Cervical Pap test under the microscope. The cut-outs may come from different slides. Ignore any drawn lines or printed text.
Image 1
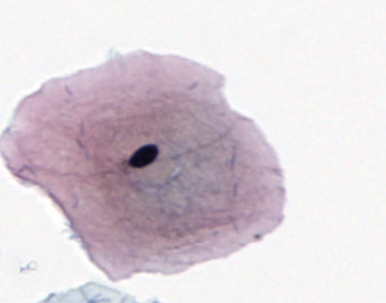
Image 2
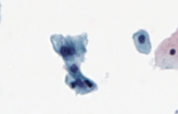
Image 1: superficial squamous cell(s)
Image 2: intermediate squamous cell(s)